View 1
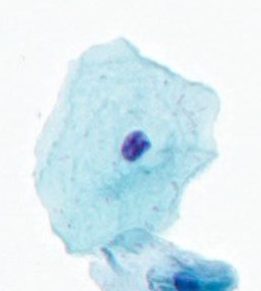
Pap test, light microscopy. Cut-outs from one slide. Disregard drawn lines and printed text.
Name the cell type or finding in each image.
This shows intermediate squamous cell(s).
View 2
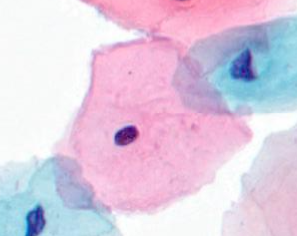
Seen here: superficial squamous cell(s) (category: normal cellular component).
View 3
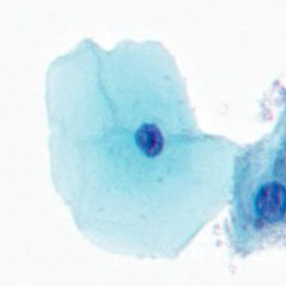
Intermediate squamous cell(s).